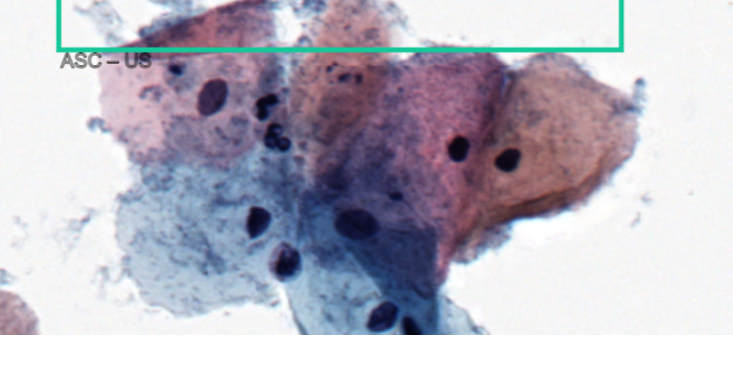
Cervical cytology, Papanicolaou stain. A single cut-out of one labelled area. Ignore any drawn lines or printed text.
Seen here: shift in flora suggestive of bacterial vaginosis (category: organism).